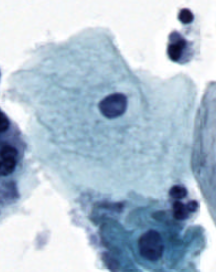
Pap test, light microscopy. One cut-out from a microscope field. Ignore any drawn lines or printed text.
Seen here: intermediate squamous cell(s) (category: normal cellular component).